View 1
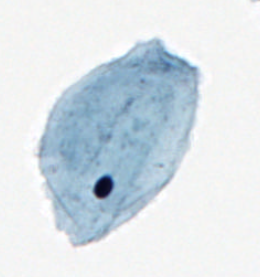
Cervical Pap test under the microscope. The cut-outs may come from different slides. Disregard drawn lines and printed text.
Finding: superficial squamous cell(s)
Category: normal cellular component
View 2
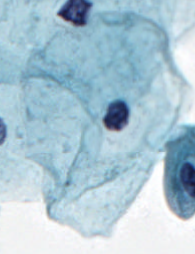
Finding: intermediate squamous cell(s)
Category: normal cellular component
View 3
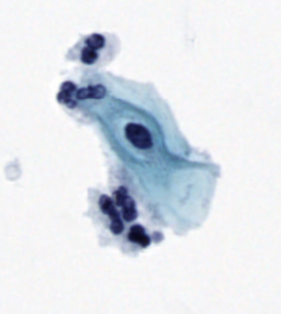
Finding: intermediate squamous cell(s)
Category: normal cellular component
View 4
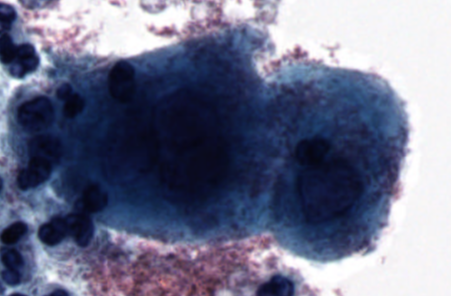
Finding: cell(s) infected with herpes simplex virus (HSV)
Category: organism